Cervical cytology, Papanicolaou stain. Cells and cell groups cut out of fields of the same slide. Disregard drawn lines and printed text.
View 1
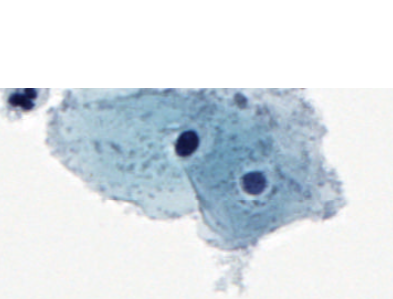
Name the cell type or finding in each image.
Interpretation: Gardnerella vaginalis (shift in flora suggestive of bacterial vaginosis).
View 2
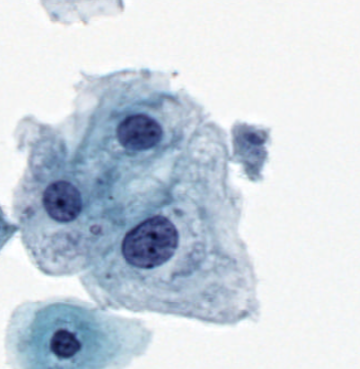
Read as squamous cell(s) with repair.
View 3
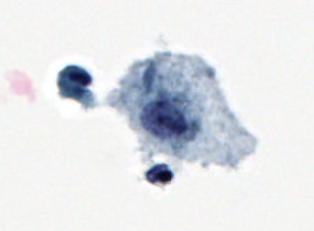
This shows Gardnerella vaginalis (shift in flora suggestive of bacterial vaginosis).
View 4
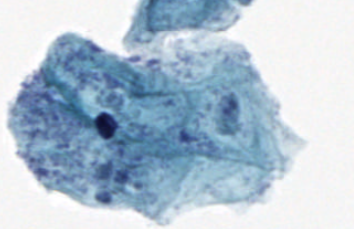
Gardnerella vaginalis (shift in flora suggestive of bacterial vaginosis).
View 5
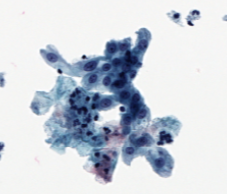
This shows squamous metaplasia.